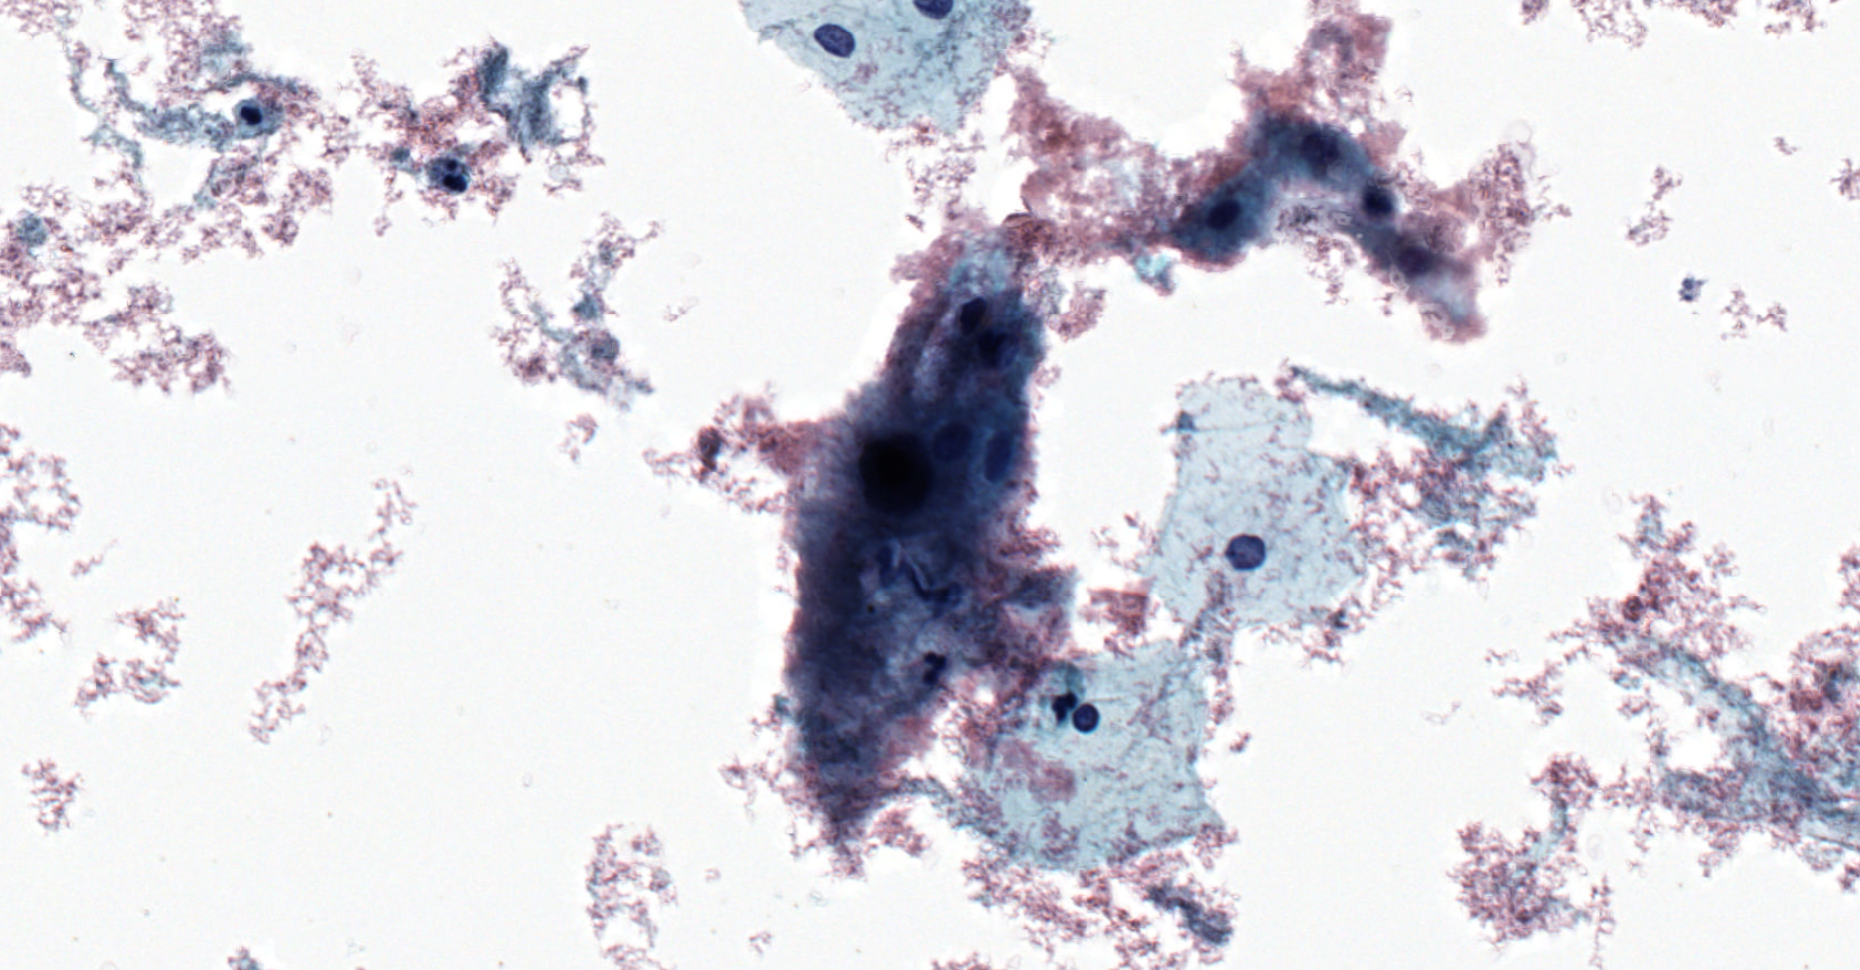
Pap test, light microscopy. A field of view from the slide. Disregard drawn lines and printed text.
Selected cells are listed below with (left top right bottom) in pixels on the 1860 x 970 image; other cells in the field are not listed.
1. Intermediate squamous cell(s): (734 0 1075 160)
2. Superficial squamous cell(s): (959 661 1274 945)
3. Intermediate squamous cell(s): (1146 383 1395 633)